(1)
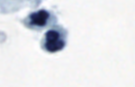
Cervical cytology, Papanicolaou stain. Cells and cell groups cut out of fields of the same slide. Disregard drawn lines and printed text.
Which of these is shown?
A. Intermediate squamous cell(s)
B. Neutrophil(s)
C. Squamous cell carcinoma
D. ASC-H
B. Neutrophil(s)
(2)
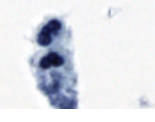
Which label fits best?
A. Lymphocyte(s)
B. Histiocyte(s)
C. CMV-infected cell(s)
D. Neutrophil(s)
D. Neutrophil(s)
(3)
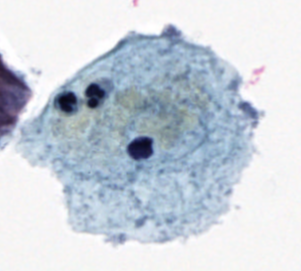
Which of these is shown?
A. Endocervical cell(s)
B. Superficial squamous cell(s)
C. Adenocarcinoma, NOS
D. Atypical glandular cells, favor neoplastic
B. Superficial squamous cell(s)